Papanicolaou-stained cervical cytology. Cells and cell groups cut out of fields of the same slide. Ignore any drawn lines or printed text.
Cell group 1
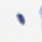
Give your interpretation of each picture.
Read as Trichomonas vaginalis.
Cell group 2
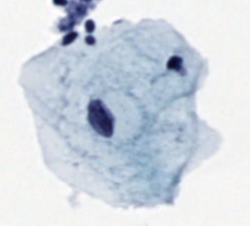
This shows intermediate squamous cell(s).
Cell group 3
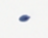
Interpretation: Trichomonas vaginalis.
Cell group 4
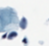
Trichomonas vaginalis.